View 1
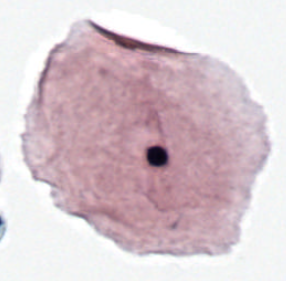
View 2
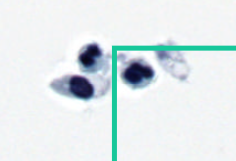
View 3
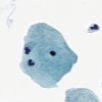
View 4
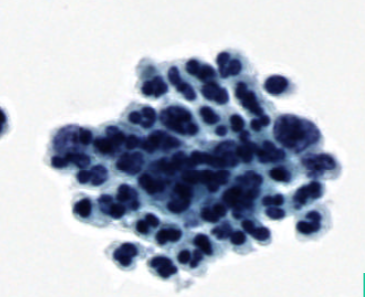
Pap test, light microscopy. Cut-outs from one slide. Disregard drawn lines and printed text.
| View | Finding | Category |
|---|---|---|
| 1 | superficial squamous cell(s) | normal cellular component |
| 2 | polymorphonuclear neutrophil(s) | - |
| 3 | superficial squamous cell(s) | normal cellular component |
| 4 | polymorphonuclear neutrophil(s) | - |